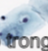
Pap test, light microscopy.
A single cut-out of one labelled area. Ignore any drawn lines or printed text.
Squamous cell(s) with a perinuclear halo.